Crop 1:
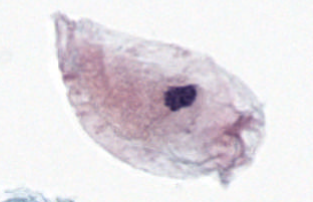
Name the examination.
Pap test, light microscopy.
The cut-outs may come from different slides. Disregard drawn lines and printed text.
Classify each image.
Read as superficial squamous cell(s).
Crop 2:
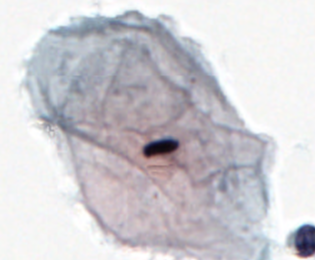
Superficial squamous cell(s).
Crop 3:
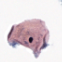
Read as superficial squamous cell(s).
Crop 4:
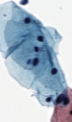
Intermediate squamous cell(s).
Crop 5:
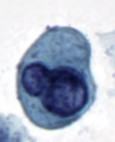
Seen here: ASC-H (category: epithelial cell abnormality, squamous).